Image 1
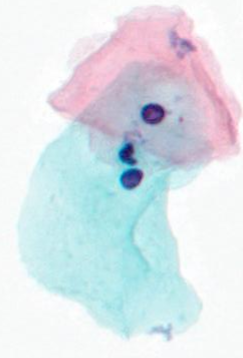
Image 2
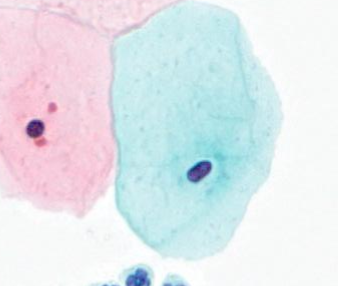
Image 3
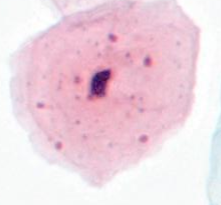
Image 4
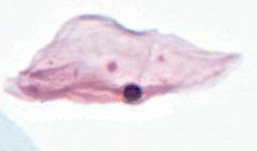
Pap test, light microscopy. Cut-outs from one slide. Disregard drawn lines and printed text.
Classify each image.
Image 1: superficial squamous cell(s)
Image 2: superficial squamous cell(s)
Image 3: superficial squamous cell(s)
Image 4: superficial squamous cell(s)